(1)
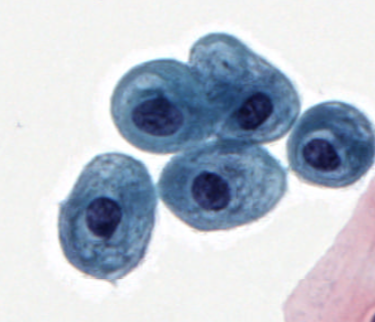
Cervical Pap test under the microscope.
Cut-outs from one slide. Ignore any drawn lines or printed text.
Parabasal cell(s).
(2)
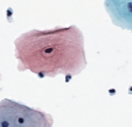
Superficial squamous cell(s).
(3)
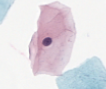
The finding here is superficial squamous cell(s).
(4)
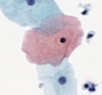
Superficial squamous cell(s).
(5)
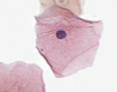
Superficial squamous cell(s).